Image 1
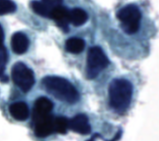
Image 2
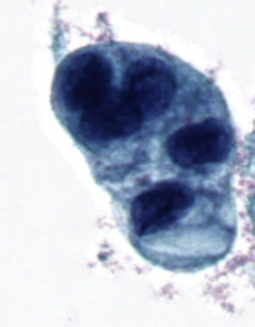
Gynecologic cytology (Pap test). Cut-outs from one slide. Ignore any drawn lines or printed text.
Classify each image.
Image 1: adenocarcinoma, NOS
Image 2: adenocarcinoma, NOS